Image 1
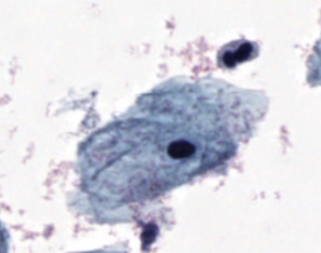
Cervical Pap test under the microscope.
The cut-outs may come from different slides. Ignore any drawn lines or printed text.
{"finding": "superficial squamous cell(s)", "category": "normal cellular component"}
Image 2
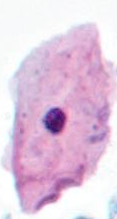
{"finding": "superficial squamous cell(s)", "category": "normal cellular component"}